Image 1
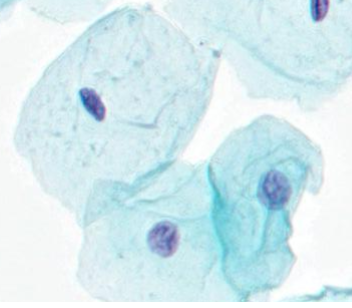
Cervical cytology, Papanicolaou stain.
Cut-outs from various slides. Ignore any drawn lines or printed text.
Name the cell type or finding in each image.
Seen here: intermediate squamous cell(s) (category: normal cellular component).
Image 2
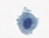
Seen here: squamous metaplasia (category: non-neoplastic finding).